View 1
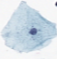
Cervical Pap test under the microscope.
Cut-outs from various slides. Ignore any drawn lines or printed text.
The finding here is intermediate squamous cell(s).
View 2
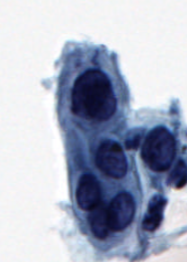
This shows high-grade squamous intraepithelial lesion (HSIL).